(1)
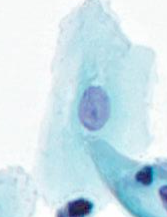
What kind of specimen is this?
Gynecologic cytology (Pap test).
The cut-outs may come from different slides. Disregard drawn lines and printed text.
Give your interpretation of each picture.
Intermediate squamous cell(s). Category: normal cellular component.
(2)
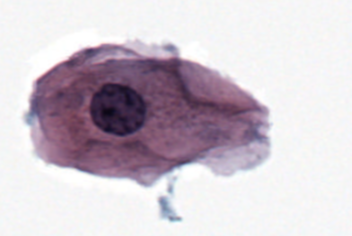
Atypical squamous cells of undetermined significance (ASC-US).
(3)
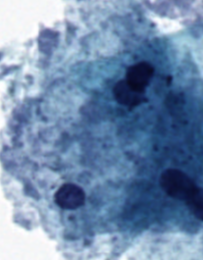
Read as Gardnerella vaginalis.
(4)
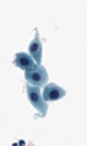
Read as squamous metaplasia.
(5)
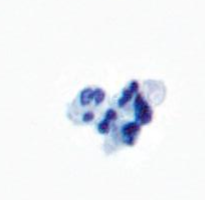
The finding here is neutrophil(s).